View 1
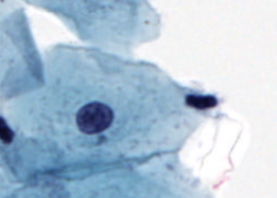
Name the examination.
Papanicolaou-stained cervical cytology.
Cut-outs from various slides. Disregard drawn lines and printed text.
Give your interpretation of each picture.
Read as intermediate squamous cell(s).
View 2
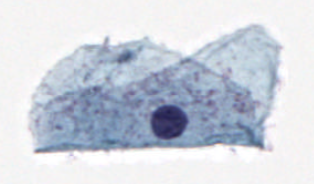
The finding here is shift in flora suggestive of bacterial vaginosis.
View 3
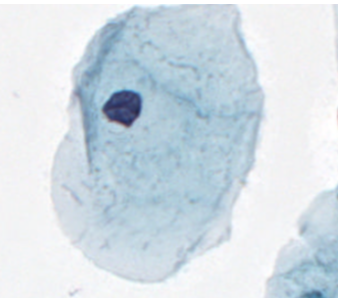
Seen here: intermediate squamous cell(s) (category: normal cellular component).
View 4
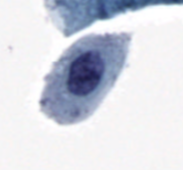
The finding here is squamous metaplasia.
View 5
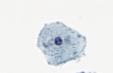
This shows intermediate squamous cell(s).
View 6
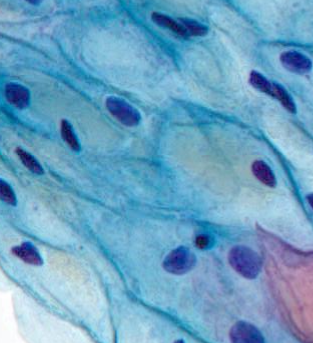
Read as superficial squamous cell(s).
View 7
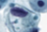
HSIL. Category: epithelial cell abnormality, squamous.
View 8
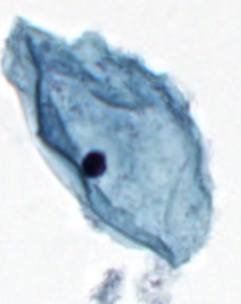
Superficial squamous cell(s). Category: normal cellular component.